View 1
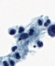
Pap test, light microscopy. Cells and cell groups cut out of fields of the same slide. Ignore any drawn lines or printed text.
Finding: neutrophil(s)
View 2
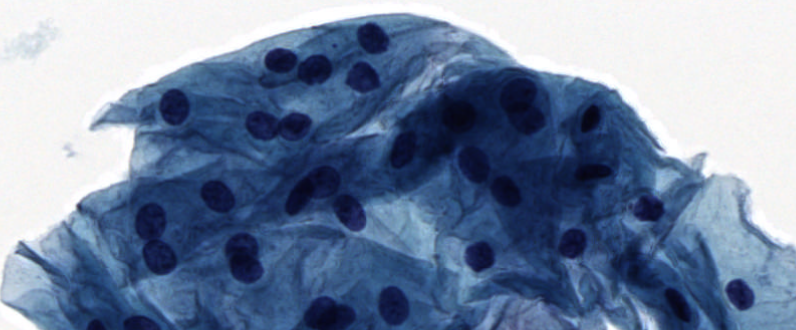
Finding: intermediate squamous cell(s)
Category: normal cellular component
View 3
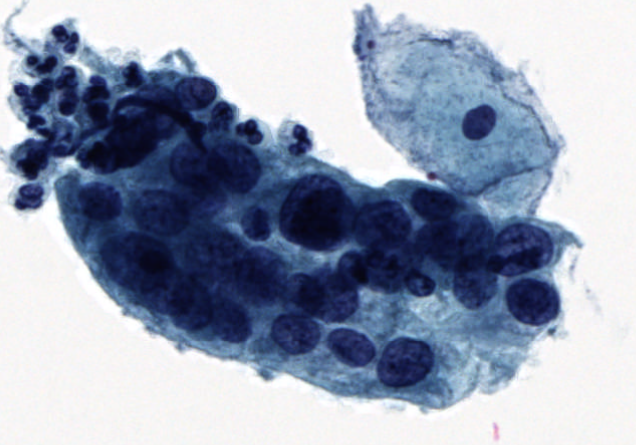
Finding: HSIL
Category: epithelial cell abnormality, squamous
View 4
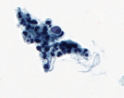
Finding: neutrophil(s)
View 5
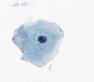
Finding: intermediate squamous cell(s)
Category: normal cellular component